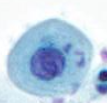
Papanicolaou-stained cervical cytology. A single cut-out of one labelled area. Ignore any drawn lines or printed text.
Interpretation: squamous metaplasia.